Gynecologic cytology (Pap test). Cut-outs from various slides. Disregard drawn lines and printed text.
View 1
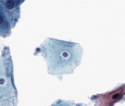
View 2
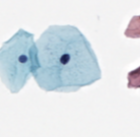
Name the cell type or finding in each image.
View 1: squamous cell(s) with a perinuclear halo
View 2: intermediate squamous cell(s)